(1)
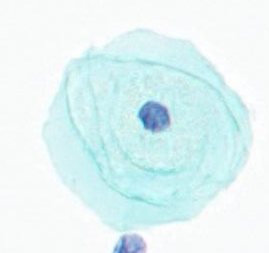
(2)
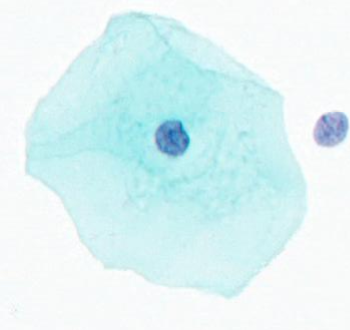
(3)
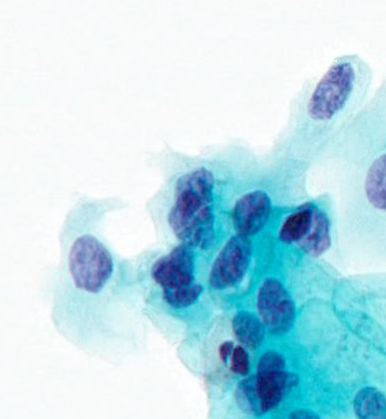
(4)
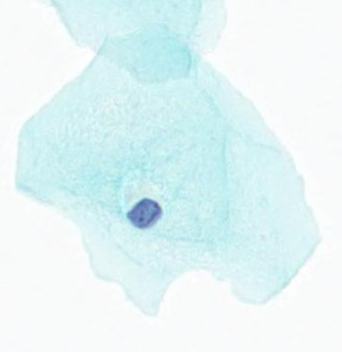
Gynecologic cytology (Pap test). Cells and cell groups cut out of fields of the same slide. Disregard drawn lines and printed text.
{"image_1": "intermediate squamous cell(s)", "image_2": "intermediate squamous cell(s)", "image_3": "ASC-H", "image_4": "intermediate squamous cell(s)"}